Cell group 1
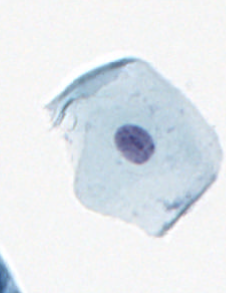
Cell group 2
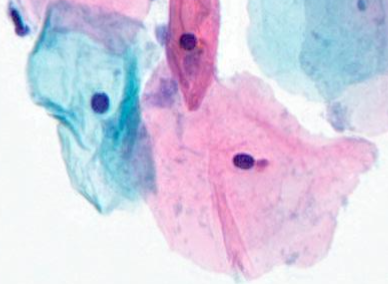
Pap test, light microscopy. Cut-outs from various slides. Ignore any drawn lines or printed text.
Cell group 1: intermediate squamous cell(s)
Cell group 2: superficial squamous cell(s)